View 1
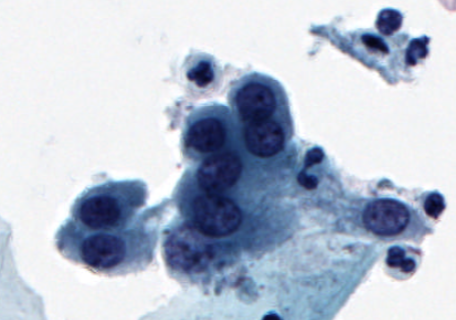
Pap test, light microscopy.
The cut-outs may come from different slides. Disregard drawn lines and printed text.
This shows squamous metaplasia.
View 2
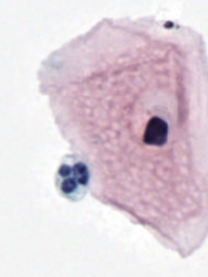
Superficial squamous cell(s). Category: normal cellular component.
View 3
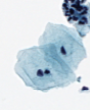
Interpretation: intermediate squamous cell(s).
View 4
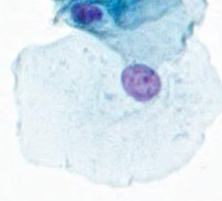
Interpretation: intermediate squamous cell(s).
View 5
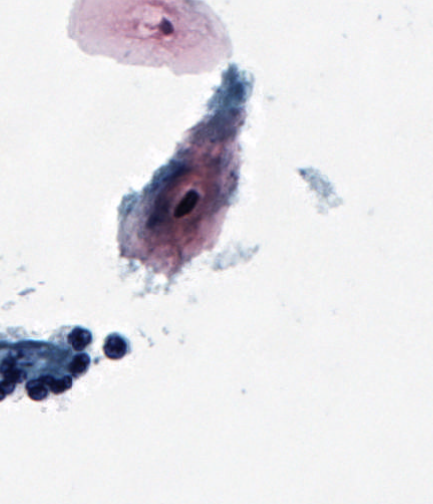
Squamous cell(s) with a perinuclear halo.
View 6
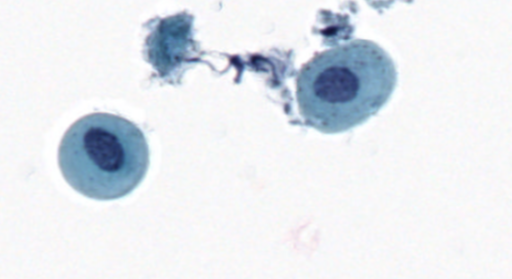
The finding here is parabasal cell(s).